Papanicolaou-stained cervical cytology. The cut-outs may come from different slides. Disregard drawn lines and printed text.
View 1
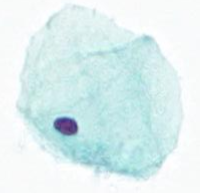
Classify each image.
Superficial squamous cell(s).
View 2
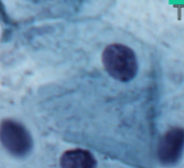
Intermediate squamous cell(s). Category: normal cellular component.
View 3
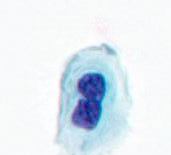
This shows LSIL.
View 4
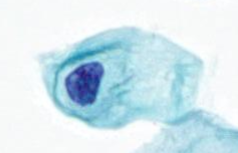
Seen here: LSIL (category: epithelial cell abnormality, squamous).
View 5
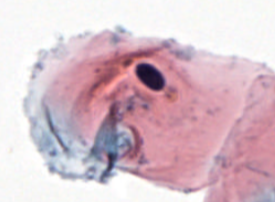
The finding here is superficial squamous cell(s).
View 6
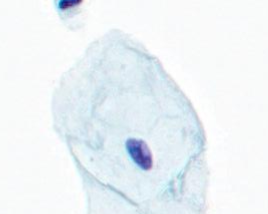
Interpretation: superficial squamous cell(s).